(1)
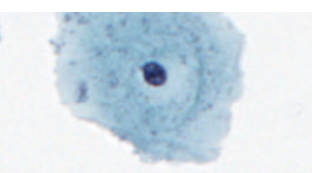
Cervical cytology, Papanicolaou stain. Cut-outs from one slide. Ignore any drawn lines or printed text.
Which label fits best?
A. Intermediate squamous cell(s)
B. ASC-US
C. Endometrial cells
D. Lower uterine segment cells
A. Intermediate squamous cell(s)
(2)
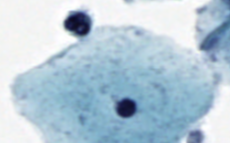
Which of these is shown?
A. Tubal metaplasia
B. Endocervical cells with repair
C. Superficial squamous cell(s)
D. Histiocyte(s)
C. Superficial squamous cell(s)